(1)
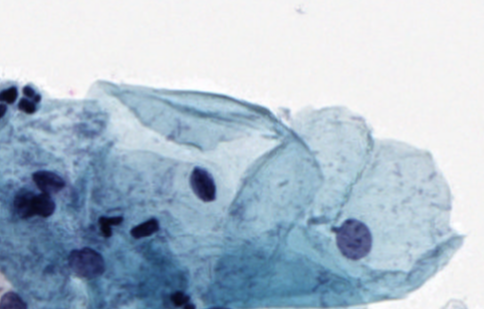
Gynecologic cytology (Pap test).
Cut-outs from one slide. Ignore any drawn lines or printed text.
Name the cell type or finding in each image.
Interpretation: intermediate squamous cell(s).
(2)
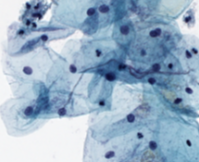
Intermediate squamous cell(s).
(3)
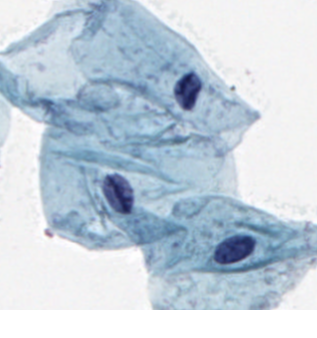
The finding here is intermediate squamous cell(s).
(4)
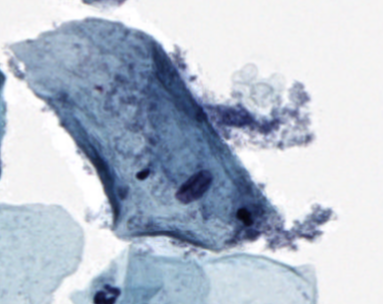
Read as Gardnerella vaginalis (shift in flora suggestive of bacterial vaginosis).
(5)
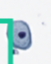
The finding here is squamous metaplasia.
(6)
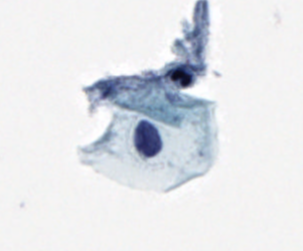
Intermediate squamous cell(s). Category: normal cellular component.
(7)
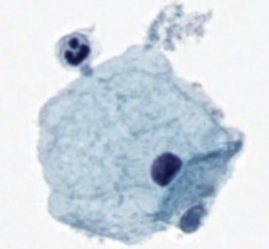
Seen here: intermediate squamous cell(s) (category: normal cellular component).
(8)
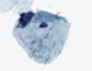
The finding here is Gardnerella vaginalis (shift in flora suggestive of bacterial vaginosis).